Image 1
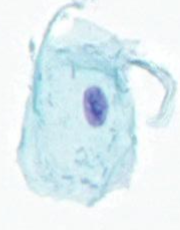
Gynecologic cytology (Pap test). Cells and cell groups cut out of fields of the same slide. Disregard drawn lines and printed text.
Intermediate squamous cell(s). Category: normal cellular component.
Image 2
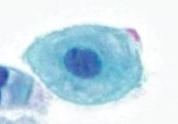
Squamous metaplasia. Category: non-neoplastic finding.
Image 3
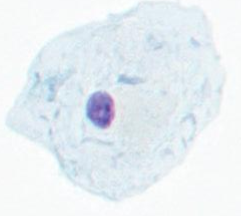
Intermediate squamous cell(s).